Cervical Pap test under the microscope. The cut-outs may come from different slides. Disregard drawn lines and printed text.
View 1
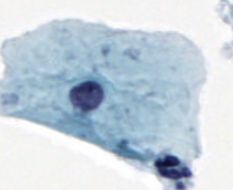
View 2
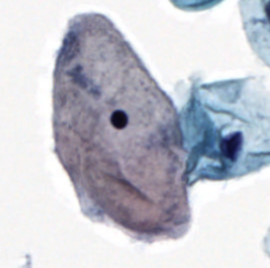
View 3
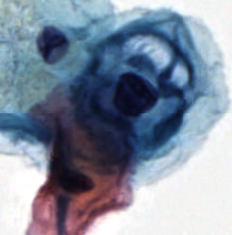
View 1: intermediate squamous cell(s)
View 2: superficial squamous cell(s)
View 3: LSIL